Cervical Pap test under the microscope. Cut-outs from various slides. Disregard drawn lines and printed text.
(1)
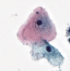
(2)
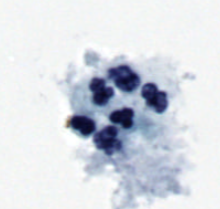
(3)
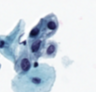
Image 1: superficial squamous cell(s)
Image 2: neutrophil(s)
Image 3: LSIL